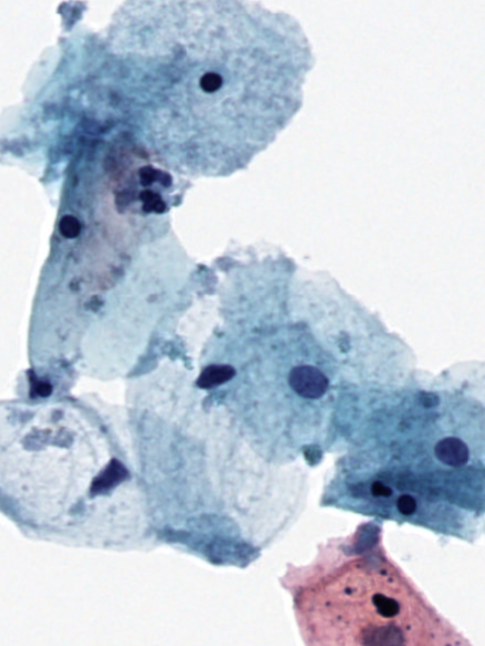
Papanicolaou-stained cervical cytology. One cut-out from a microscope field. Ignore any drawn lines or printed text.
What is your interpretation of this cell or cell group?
This shows shift in flora suggestive of bacterial vaginosis.